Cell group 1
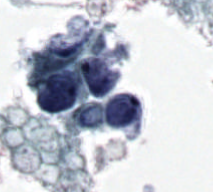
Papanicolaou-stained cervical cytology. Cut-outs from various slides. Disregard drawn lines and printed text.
This shows high-grade squamous intraepithelial lesion (HSIL).
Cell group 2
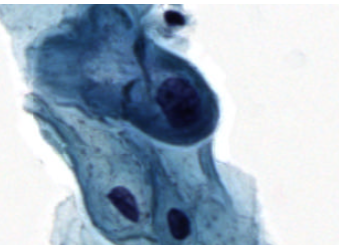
Seen here: ASC-US (category: epithelial cell abnormality, squamous).
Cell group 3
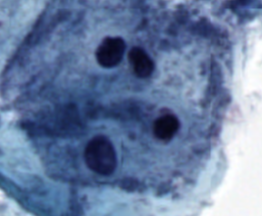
The finding here is Gardnerella vaginalis (shift in flora suggestive of bacterial vaginosis).
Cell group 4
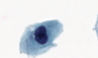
Seen here: atypical squamous cells, cannot exclude HSIL (ASC-H) (category: epithelial cell abnormality, squamous).
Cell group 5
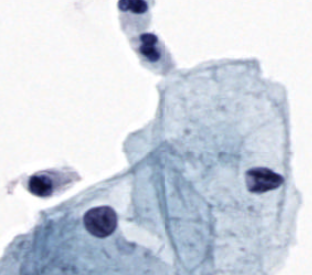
Read as intermediate squamous cell(s).